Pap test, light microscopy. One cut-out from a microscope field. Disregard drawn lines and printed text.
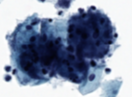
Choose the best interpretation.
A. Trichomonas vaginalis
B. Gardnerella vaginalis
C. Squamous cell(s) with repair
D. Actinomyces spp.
B. Gardnerella vaginalis